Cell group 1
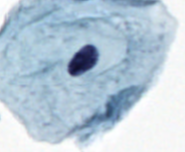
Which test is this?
Gynecologic cytology (Pap test).
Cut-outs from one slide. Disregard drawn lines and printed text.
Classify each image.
Seen here: intermediate squamous cell(s) (category: normal cellular component).
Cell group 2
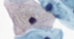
Read as superficial squamous cell(s).
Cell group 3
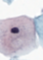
Seen here: superficial squamous cell(s) (category: normal cellular component).
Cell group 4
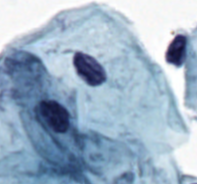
The finding here is intermediate squamous cell(s).
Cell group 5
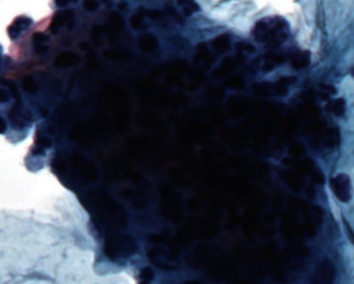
Interpretation: neutrophil(s).
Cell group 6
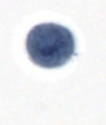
This shows Trichomonas vaginalis.